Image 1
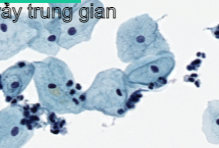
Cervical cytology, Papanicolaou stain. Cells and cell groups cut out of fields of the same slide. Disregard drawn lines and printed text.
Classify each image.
The finding here is intermediate squamous cell(s).
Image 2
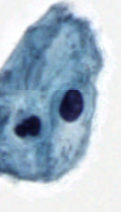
This shows intermediate squamous cell(s).
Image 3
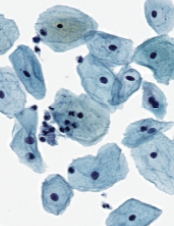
Intermediate squamous cell(s).
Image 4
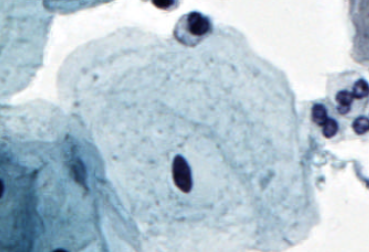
This shows intermediate squamous cell(s).
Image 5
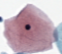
Superficial squamous cell(s).
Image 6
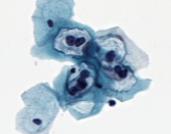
Interpretation: LSIL.